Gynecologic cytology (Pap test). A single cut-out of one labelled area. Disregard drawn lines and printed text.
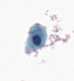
{"finding": "squamous metaplasia", "category": "non-neoplastic finding"}